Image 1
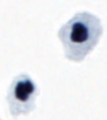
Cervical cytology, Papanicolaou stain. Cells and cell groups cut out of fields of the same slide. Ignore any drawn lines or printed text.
{"finding": "neutrophil(s)"}
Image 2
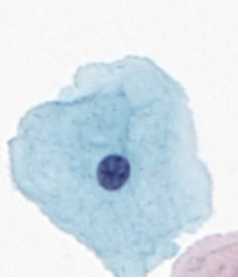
{"finding": "intermediate squamous cell(s)", "category": "normal cellular component"}
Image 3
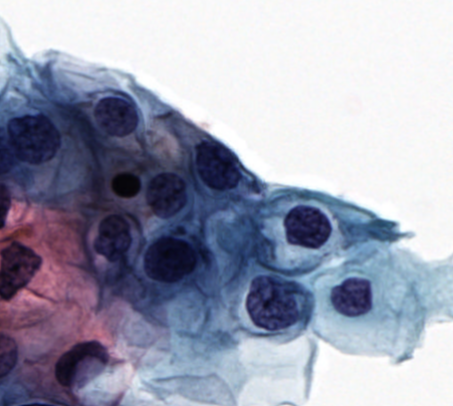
{"finding": "LSIL", "category": "epithelial cell abnormality, squamous"}